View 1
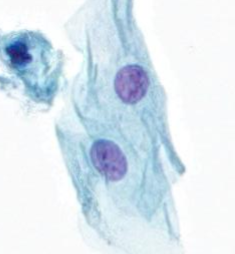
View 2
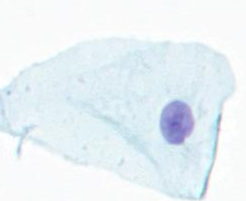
Cervical cytology, Papanicolaou stain.
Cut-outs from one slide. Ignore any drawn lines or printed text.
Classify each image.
View 1: intermediate squamous cell(s)
View 2: intermediate squamous cell(s)